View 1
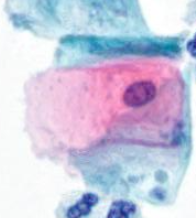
Papanicolaou-stained cervical cytology.
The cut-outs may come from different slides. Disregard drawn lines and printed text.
Finding: superficial squamous cell(s)
Category: normal cellular component
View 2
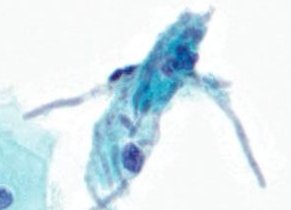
Finding: Candida spp.
Category: organism